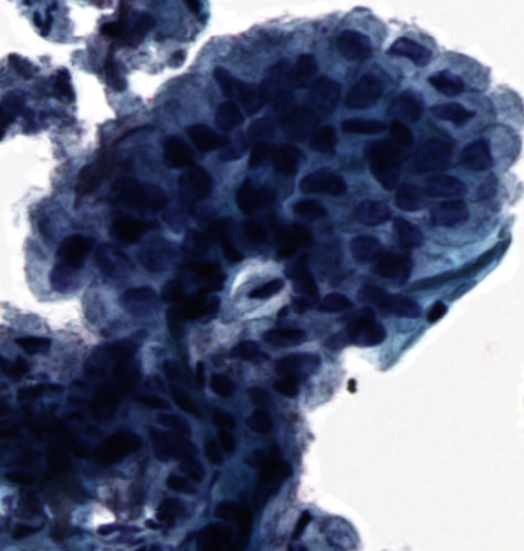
Cervical Pap test under the microscope.
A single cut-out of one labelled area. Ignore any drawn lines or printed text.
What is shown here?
Interpretation: endocervical glandular cell(s).